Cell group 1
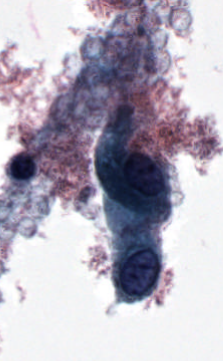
Pap test, light microscopy.
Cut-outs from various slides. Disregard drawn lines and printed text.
Endocervical cell(s). Category: normal cellular component.
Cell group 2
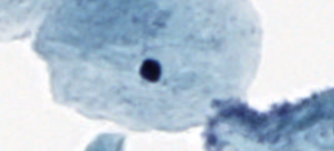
Seen here: superficial squamous cell(s) (category: normal cellular component).